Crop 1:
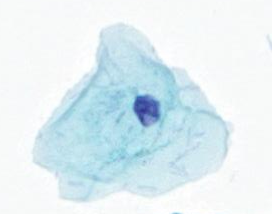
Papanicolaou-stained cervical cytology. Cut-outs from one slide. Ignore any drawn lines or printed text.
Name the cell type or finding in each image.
The finding here is intermediate squamous cell(s).
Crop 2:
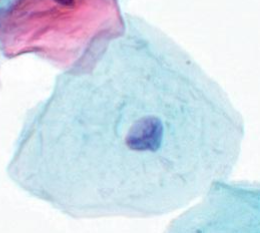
Intermediate squamous cell(s). Category: normal cellular component.
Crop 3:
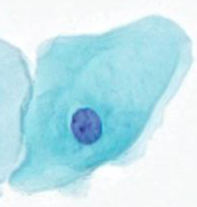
The finding here is intermediate squamous cell(s).